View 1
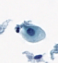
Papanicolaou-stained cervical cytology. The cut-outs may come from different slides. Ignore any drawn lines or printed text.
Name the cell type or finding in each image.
This shows parabasal cell(s).
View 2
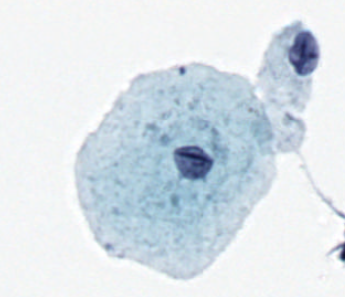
Seen here: intermediate squamous cell(s) (category: normal cellular component).
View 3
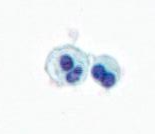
The finding here is neutrophil(s).
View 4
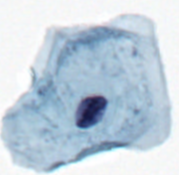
The finding here is superficial squamous cell(s).
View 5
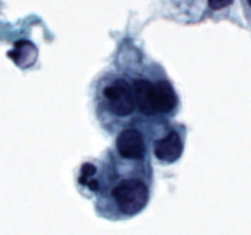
Interpretation: ASC-H.
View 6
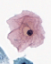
Read as superficial squamous cell(s).